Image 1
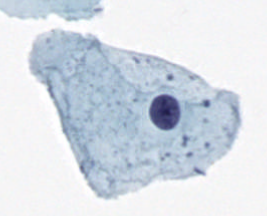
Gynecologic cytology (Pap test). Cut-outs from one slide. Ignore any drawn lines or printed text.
Finding: intermediate squamous cell(s)
Category: normal cellular component
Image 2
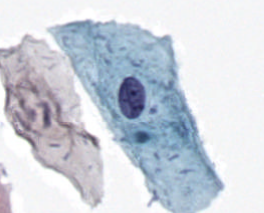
Finding: intermediate squamous cell(s)
Category: normal cellular component
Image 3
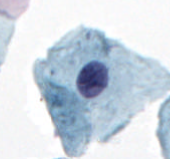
Finding: intermediate squamous cell(s)
Category: normal cellular component
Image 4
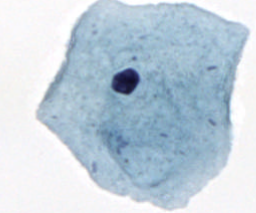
Finding: superficial squamous cell(s)
Category: normal cellular component
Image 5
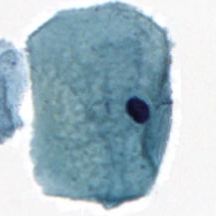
Finding: superficial squamous cell(s)
Category: normal cellular component
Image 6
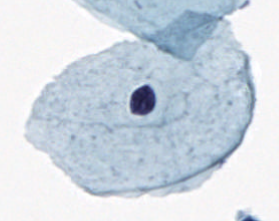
Finding: superficial squamous cell(s)
Category: normal cellular component